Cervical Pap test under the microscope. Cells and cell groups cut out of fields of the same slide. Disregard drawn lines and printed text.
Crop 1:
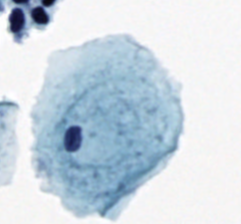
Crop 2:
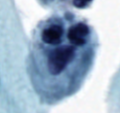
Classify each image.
Crop 1: intermediate squamous cell(s)
Crop 2: squamous metaplasia